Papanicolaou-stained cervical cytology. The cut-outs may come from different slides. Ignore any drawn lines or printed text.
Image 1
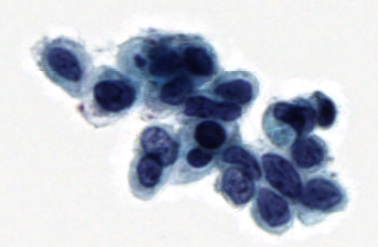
Finding: HSIL
Category: epithelial cell abnormality, squamous
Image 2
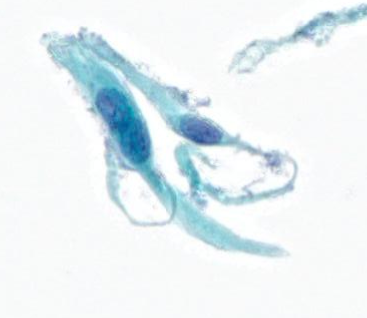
Finding: ASC-H
Category: epithelial cell abnormality, squamous
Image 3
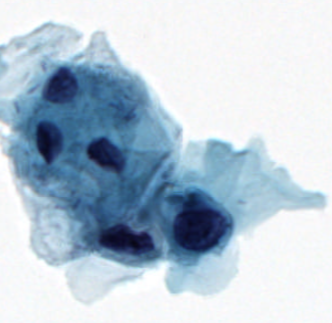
Finding: low-grade squamous intraepithelial lesion (LSIL)
Category: epithelial cell abnormality, squamous
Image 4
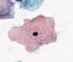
Finding: superficial squamous cell(s)
Category: normal cellular component
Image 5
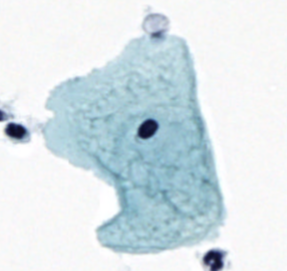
Finding: superficial squamous cell(s)
Category: normal cellular component
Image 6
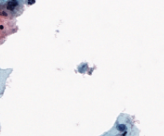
Finding: Trichomonas vaginalis
Category: organism